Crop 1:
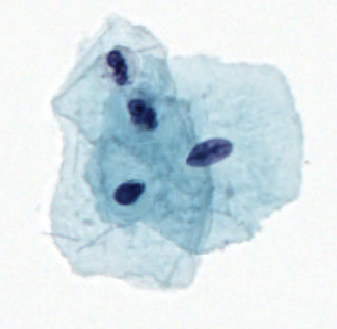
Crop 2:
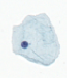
Pap test, light microscopy.
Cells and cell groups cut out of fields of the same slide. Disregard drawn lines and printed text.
Crop 1: intermediate squamous cell(s)
Crop 2: superficial squamous cell(s)